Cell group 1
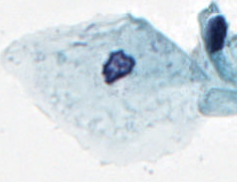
Gynecologic cytology (Pap test).
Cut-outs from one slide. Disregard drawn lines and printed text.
Intermediate squamous cell(s). Category: normal cellular component.
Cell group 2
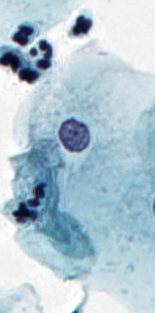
This shows intermediate squamous cell(s).
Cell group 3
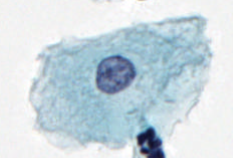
Interpretation: intermediate squamous cell(s).
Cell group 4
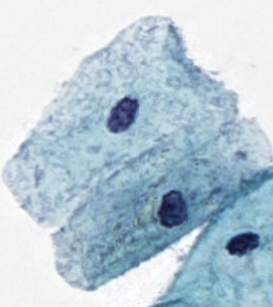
The finding here is intermediate squamous cell(s).